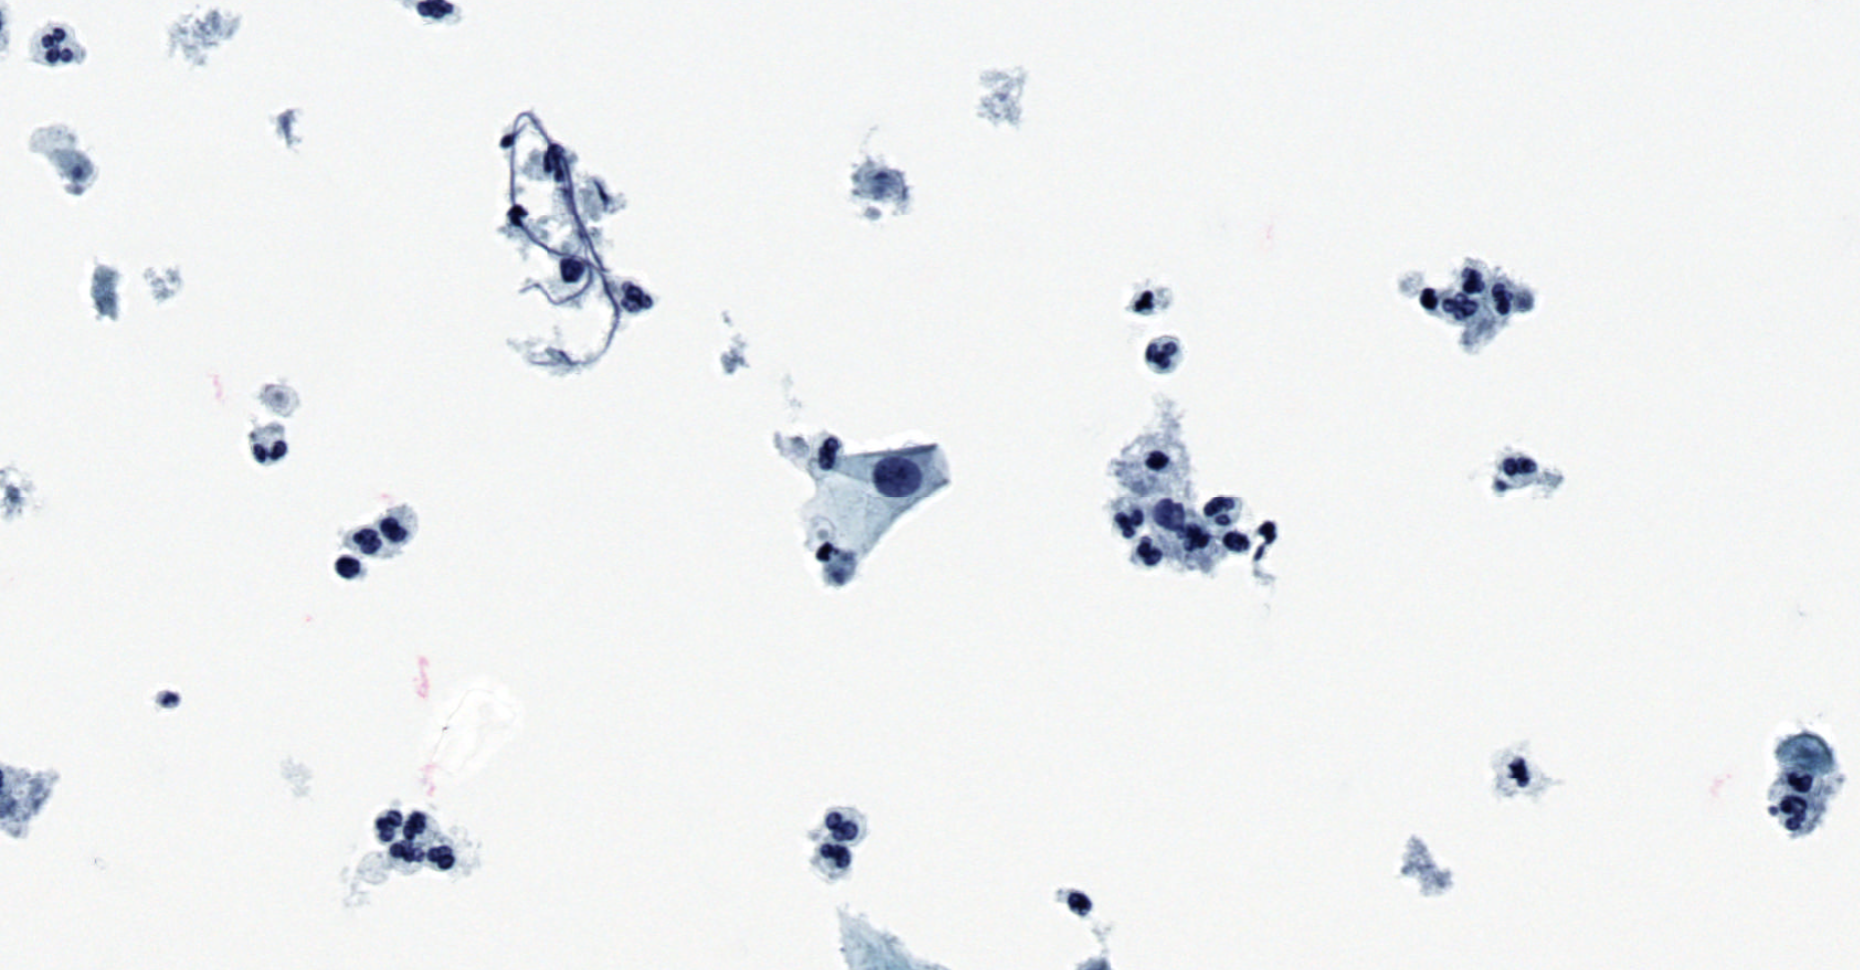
Cervical Pap test under the microscope.
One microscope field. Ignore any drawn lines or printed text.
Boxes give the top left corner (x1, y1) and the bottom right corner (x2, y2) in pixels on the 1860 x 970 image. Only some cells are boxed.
- x1=750, y1=371, x2=1012, y2=611: squamous cell(s) with repair